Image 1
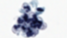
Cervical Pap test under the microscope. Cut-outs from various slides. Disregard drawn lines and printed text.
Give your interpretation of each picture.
Polymorphonuclear neutrophil(s).
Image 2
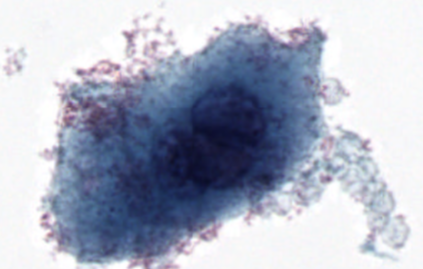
Interpretation: cellular changes consistent with herpes simplex virus.
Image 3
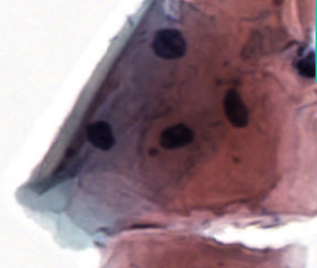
Seen here: superficial squamous cell(s) (category: normal cellular component).
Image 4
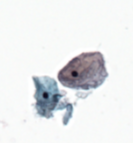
Interpretation: superficial squamous cell(s).
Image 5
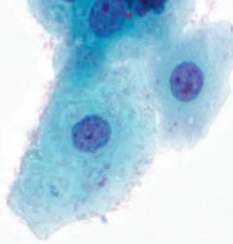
Read as intermediate squamous cell(s).
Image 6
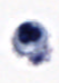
The finding here is polymorphonuclear neutrophil(s).
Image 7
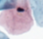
The finding here is superficial squamous cell(s).
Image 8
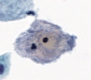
Seen here: shift in flora suggestive of bacterial vaginosis (category: organism).